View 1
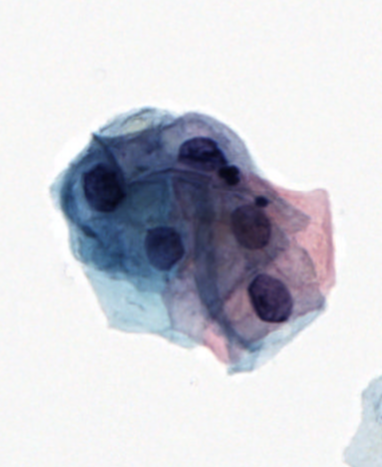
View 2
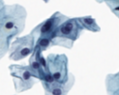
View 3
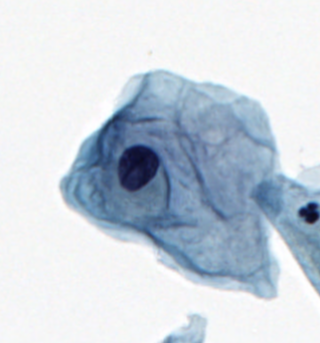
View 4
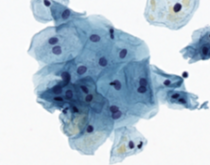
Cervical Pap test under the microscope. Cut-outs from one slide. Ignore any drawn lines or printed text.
View 1: LSIL
View 2: ASC-US
View 3: intermediate squamous cell(s)
View 4: intermediate squamous cell(s)